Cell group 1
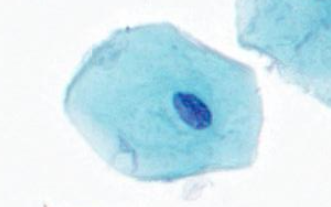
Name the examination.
Gynecologic cytology (Pap test).
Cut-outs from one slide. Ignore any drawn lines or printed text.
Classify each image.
Seen here: intermediate squamous cell(s) (category: normal cellular component).
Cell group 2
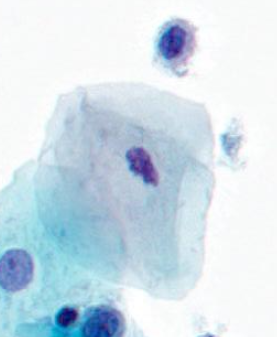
Read as superficial squamous cell(s).
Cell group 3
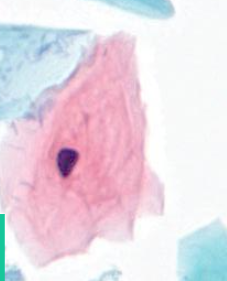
Superficial squamous cell(s). Category: normal cellular component.
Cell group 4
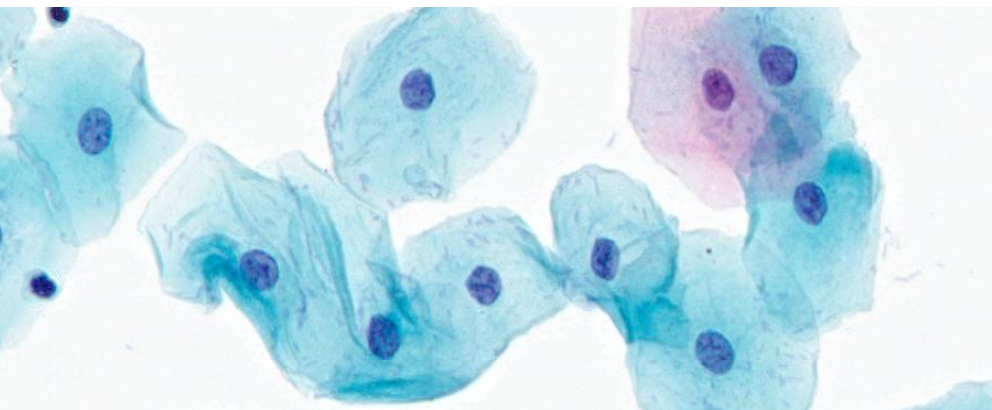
Read as intermediate squamous cell(s).
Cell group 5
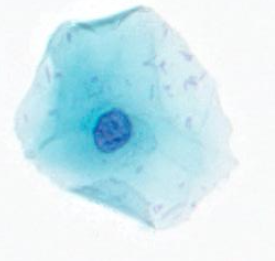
Seen here: intermediate squamous cell(s) (category: normal cellular component).
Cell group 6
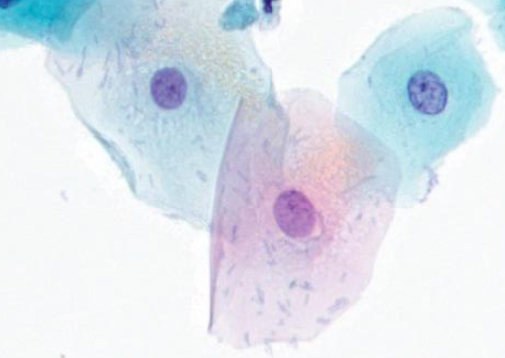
Intermediate squamous cell(s). Category: normal cellular component.
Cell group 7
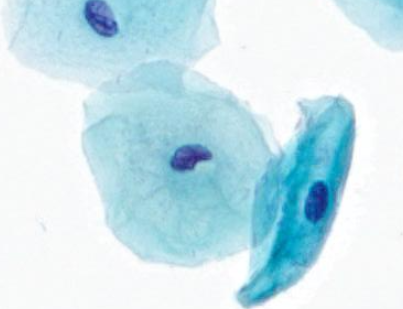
Seen here: intermediate squamous cell(s) (category: normal cellular component).
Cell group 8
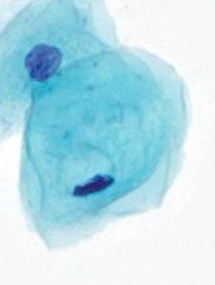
Interpretation: superficial squamous cell(s).